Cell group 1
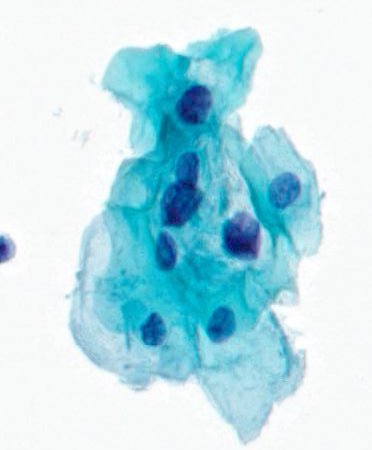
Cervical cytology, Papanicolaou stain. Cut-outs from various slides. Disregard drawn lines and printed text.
Atypical squamous cells of undetermined significance (ASC-US).
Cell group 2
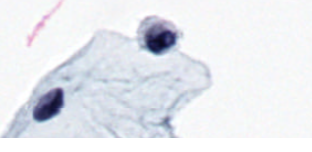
Interpretation: intermediate squamous cell(s).
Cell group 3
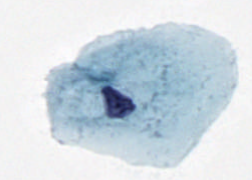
Read as intermediate squamous cell(s).
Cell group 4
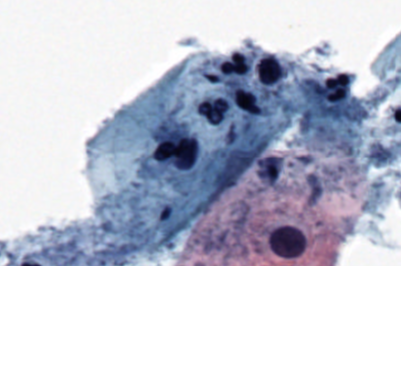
Shift in flora suggestive of bacterial vaginosis.